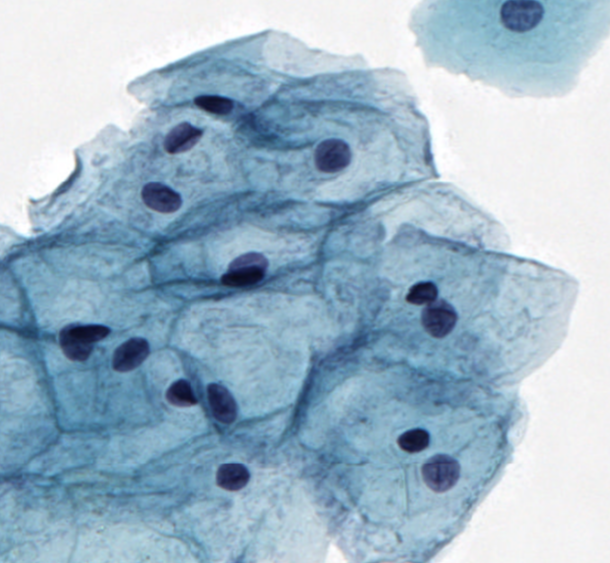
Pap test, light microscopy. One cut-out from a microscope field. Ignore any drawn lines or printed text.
Finding: intermediate squamous cell(s)
Category: normal cellular component